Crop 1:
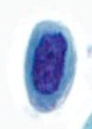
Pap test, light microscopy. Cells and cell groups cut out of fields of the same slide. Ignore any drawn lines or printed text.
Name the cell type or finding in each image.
Read as high-grade squamous intraepithelial lesion (HSIL).
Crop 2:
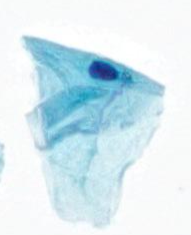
Read as intermediate squamous cell(s).
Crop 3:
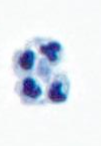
Interpretation: polymorphonuclear neutrophil(s).
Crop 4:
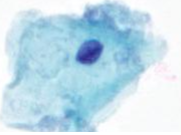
Intermediate squamous cell(s).
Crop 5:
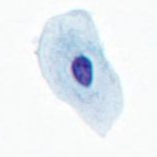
This shows intermediate squamous cell(s).